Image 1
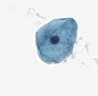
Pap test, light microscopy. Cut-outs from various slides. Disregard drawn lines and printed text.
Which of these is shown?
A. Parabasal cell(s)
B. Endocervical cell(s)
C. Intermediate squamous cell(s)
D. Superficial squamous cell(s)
C. Intermediate squamous cell(s)
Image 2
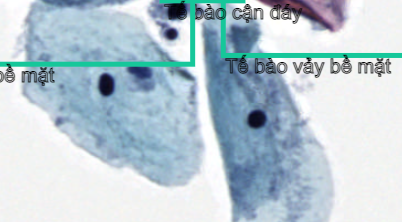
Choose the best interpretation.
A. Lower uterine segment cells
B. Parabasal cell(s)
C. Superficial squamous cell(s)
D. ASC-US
C. Superficial squamous cell(s)
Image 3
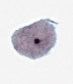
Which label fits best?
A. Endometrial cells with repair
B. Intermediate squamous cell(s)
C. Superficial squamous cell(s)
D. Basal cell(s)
C. Superficial squamous cell(s)